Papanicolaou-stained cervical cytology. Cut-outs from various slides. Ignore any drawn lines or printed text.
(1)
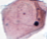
Seen here: superficial squamous cell(s) (category: normal cellular component).
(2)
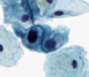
This shows low-grade squamous intraepithelial lesion (LSIL).
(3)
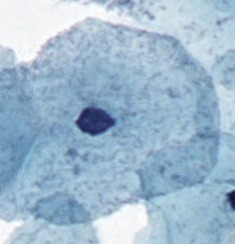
Seen here: intermediate squamous cell(s) (category: normal cellular component).